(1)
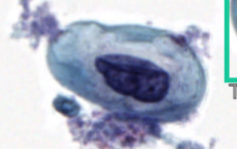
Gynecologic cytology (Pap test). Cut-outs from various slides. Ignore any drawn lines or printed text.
{"finding": "HSIL", "category": "epithelial cell abnormality, squamous"}
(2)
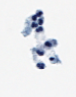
{"finding": "neutrophil(s)"}
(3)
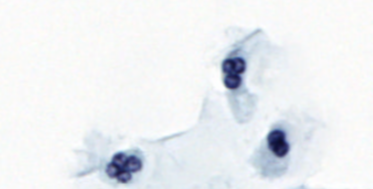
{"finding": "neutrophil(s)"}
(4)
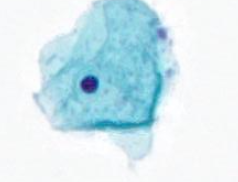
{"finding": "superficial squamous cell(s)", "category": "normal cellular component"}
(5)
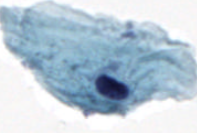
{"finding": "superficial squamous cell(s)", "category": "normal cellular component"}